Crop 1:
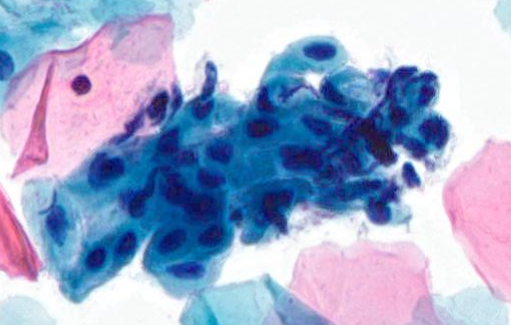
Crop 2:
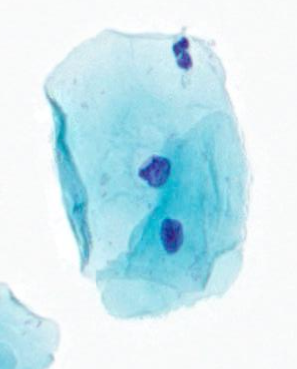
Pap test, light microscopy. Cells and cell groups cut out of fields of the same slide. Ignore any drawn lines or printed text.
Crop 1: squamous metaplasia
Crop 2: intermediate squamous cell(s)